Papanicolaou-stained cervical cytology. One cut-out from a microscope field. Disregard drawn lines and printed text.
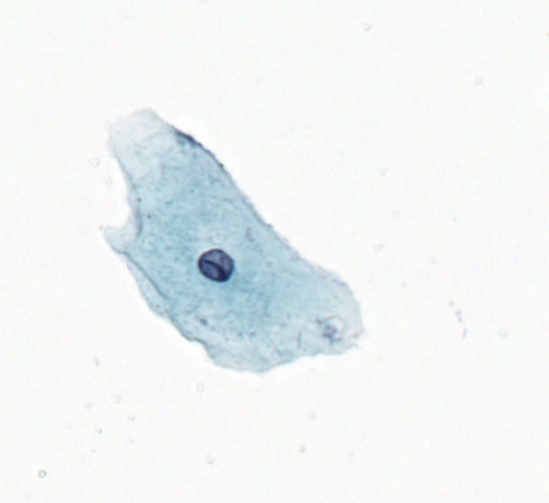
Interpretation: intermediate squamous cell(s).